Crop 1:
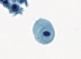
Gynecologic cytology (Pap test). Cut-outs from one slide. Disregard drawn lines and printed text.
Parabasal cell(s). Category: normal cellular component.
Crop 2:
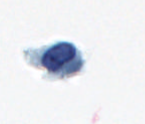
Seen here: parabasal cell(s) (category: normal cellular component).
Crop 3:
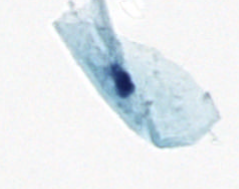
Seen here: superficial squamous cell(s) (category: normal cellular component).
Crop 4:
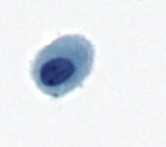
Read as parabasal cell(s).
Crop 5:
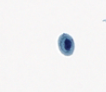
Read as parabasal cell(s).